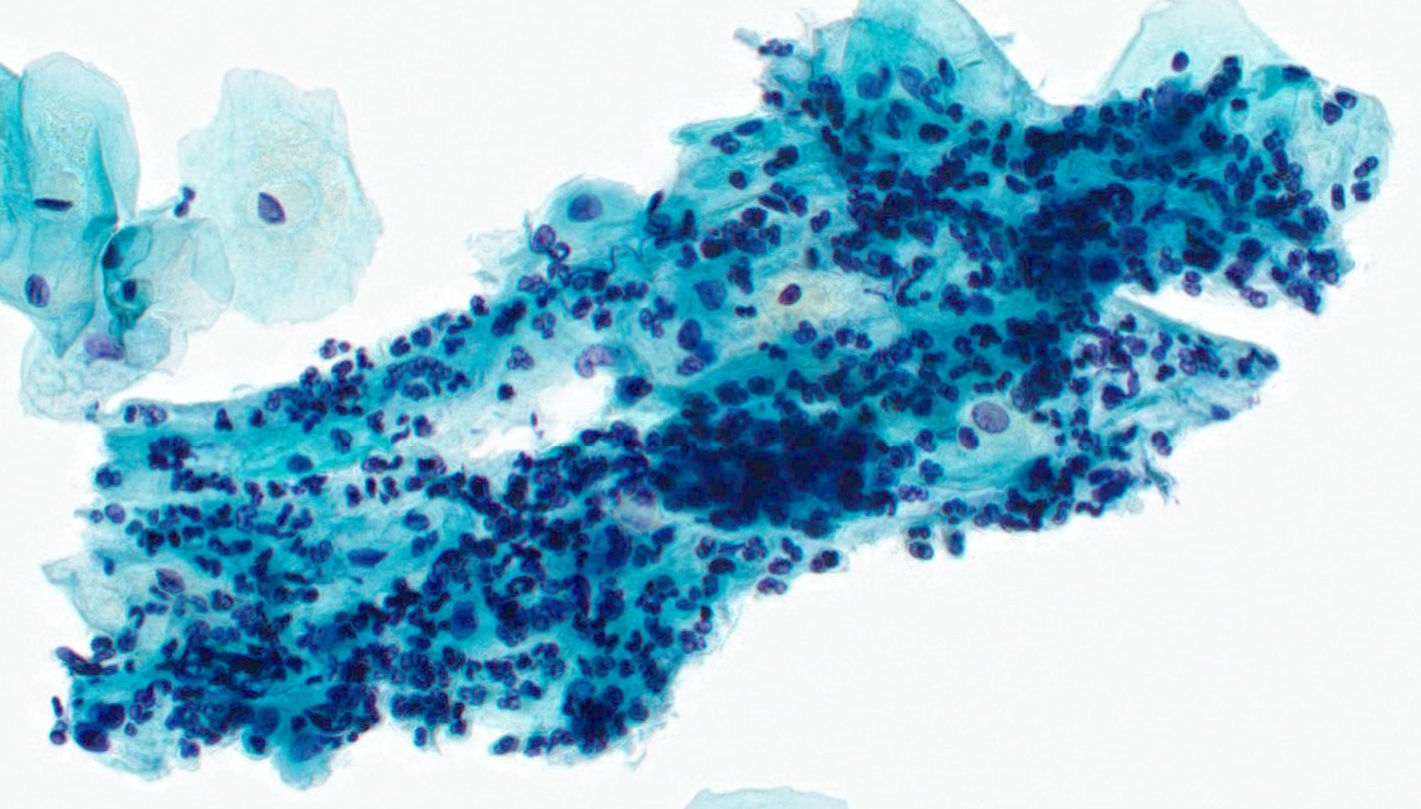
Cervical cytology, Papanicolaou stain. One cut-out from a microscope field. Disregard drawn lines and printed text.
This shows neutrophil(s).